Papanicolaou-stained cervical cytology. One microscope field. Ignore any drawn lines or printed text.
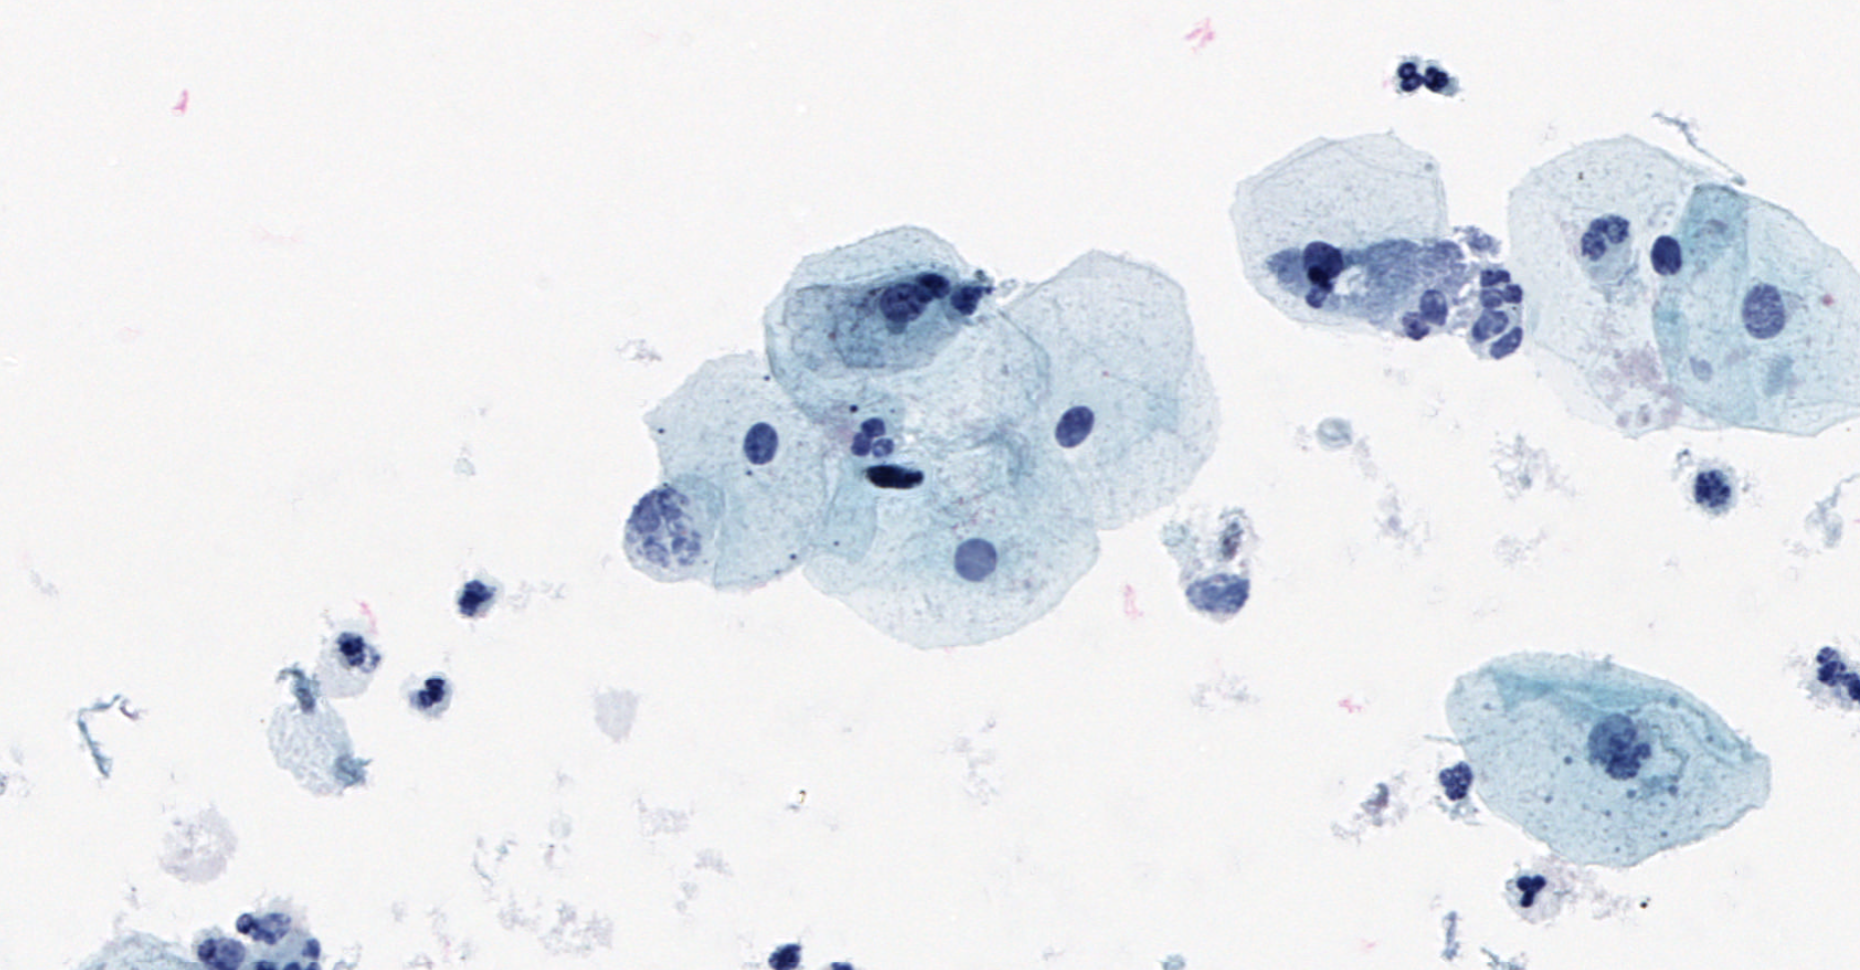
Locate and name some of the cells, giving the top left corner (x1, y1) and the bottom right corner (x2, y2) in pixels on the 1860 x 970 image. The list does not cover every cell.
1. Polymorphonuclear neutrophil(s): x1=245, y1=523, x2=511, y2=772
2. Intermediate squamous cell(s): x1=607, y1=219, x2=1228, y2=687
3. Intermediate squamous cell(s): x1=1418, y1=624, x2=1836, y2=936
4. Intermediate squamous cell(s): x1=1536, y1=97, x2=1860, y2=504